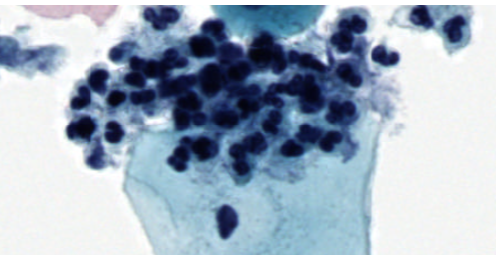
Cervical cytology, Papanicolaou stain.
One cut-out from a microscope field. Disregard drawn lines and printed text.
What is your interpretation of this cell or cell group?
The finding here is polymorphonuclear neutrophil(s).